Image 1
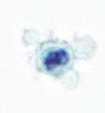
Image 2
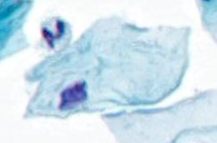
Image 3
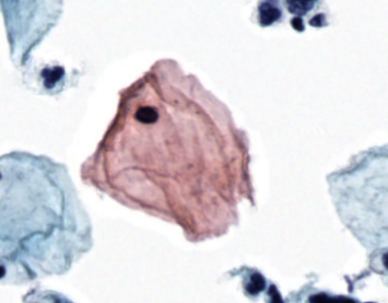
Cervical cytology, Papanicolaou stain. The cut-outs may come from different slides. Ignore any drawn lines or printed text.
Image 1: polymorphonuclear neutrophil(s)
Image 2: intermediate squamous cell(s)
Image 3: superficial squamous cell(s)